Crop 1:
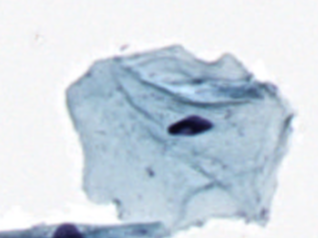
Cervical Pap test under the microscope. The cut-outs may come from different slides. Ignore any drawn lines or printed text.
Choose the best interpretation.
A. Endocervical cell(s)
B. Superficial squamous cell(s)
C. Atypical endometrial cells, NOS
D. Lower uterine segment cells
B. Superficial squamous cell(s)
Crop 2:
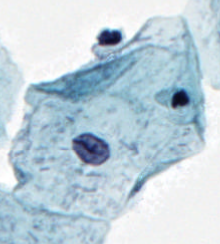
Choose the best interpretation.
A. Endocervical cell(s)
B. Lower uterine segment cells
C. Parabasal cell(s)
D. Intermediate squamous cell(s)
D. Intermediate squamous cell(s)
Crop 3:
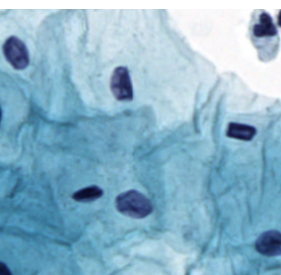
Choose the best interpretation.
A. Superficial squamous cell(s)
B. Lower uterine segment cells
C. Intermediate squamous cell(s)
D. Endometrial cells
C. Intermediate squamous cell(s)